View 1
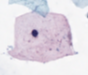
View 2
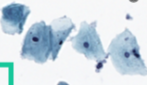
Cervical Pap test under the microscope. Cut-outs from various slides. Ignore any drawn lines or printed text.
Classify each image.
View 1: superficial squamous cell(s)
View 2: intermediate squamous cell(s)